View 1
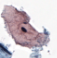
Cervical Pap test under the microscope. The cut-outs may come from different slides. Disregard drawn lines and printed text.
Read as superficial squamous cell(s).
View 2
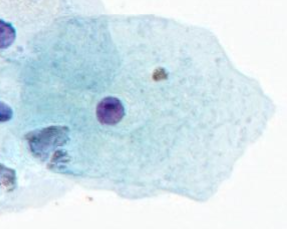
Interpretation: intermediate squamous cell(s).
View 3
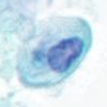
Interpretation: parabasal cell(s).
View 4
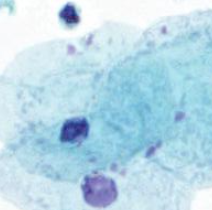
Read as Gardnerella vaginalis (shift in flora suggestive of bacterial vaginosis).
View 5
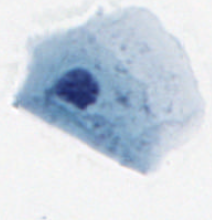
This shows intermediate squamous cell(s).